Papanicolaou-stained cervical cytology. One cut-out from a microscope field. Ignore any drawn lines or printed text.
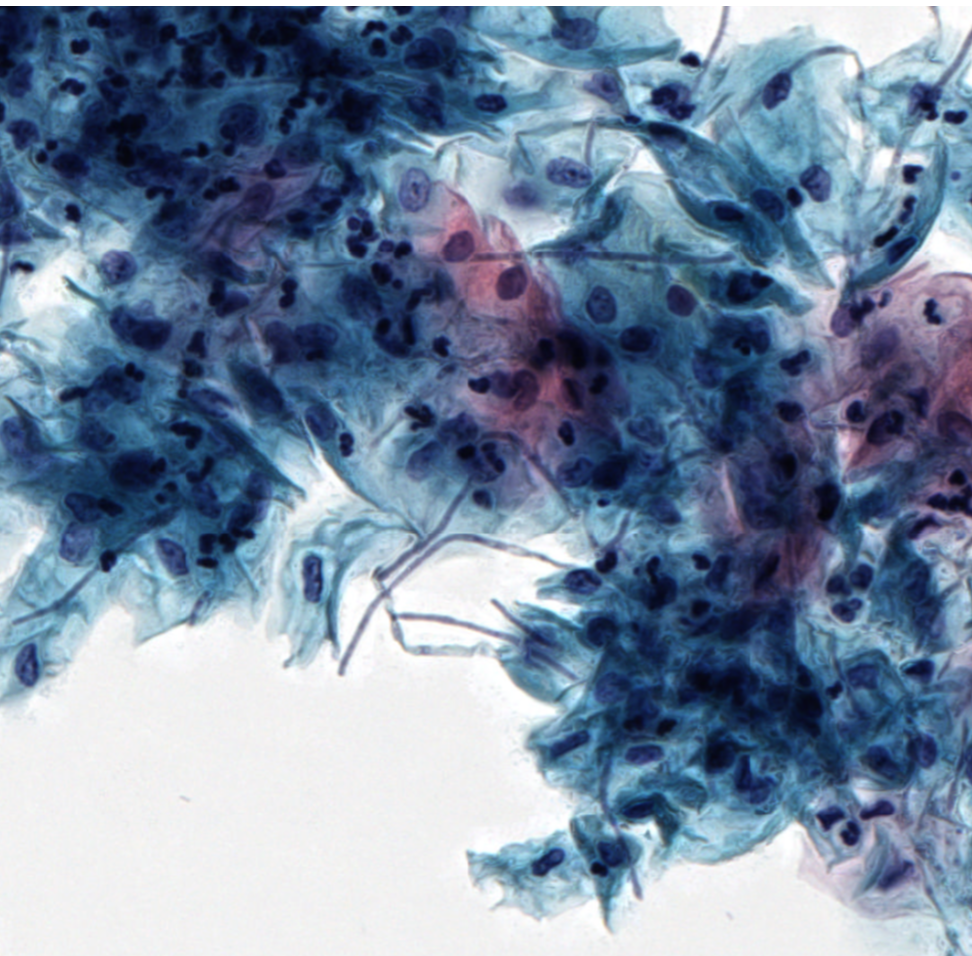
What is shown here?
Interpretation: fungal organisms morphologically consistent with Candida spp.